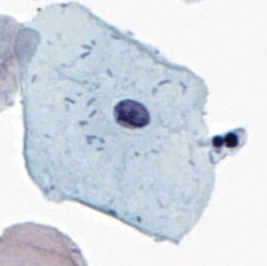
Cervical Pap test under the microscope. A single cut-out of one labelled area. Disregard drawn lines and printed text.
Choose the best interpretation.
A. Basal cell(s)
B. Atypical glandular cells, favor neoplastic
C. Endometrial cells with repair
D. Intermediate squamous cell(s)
D. Intermediate squamous cell(s)